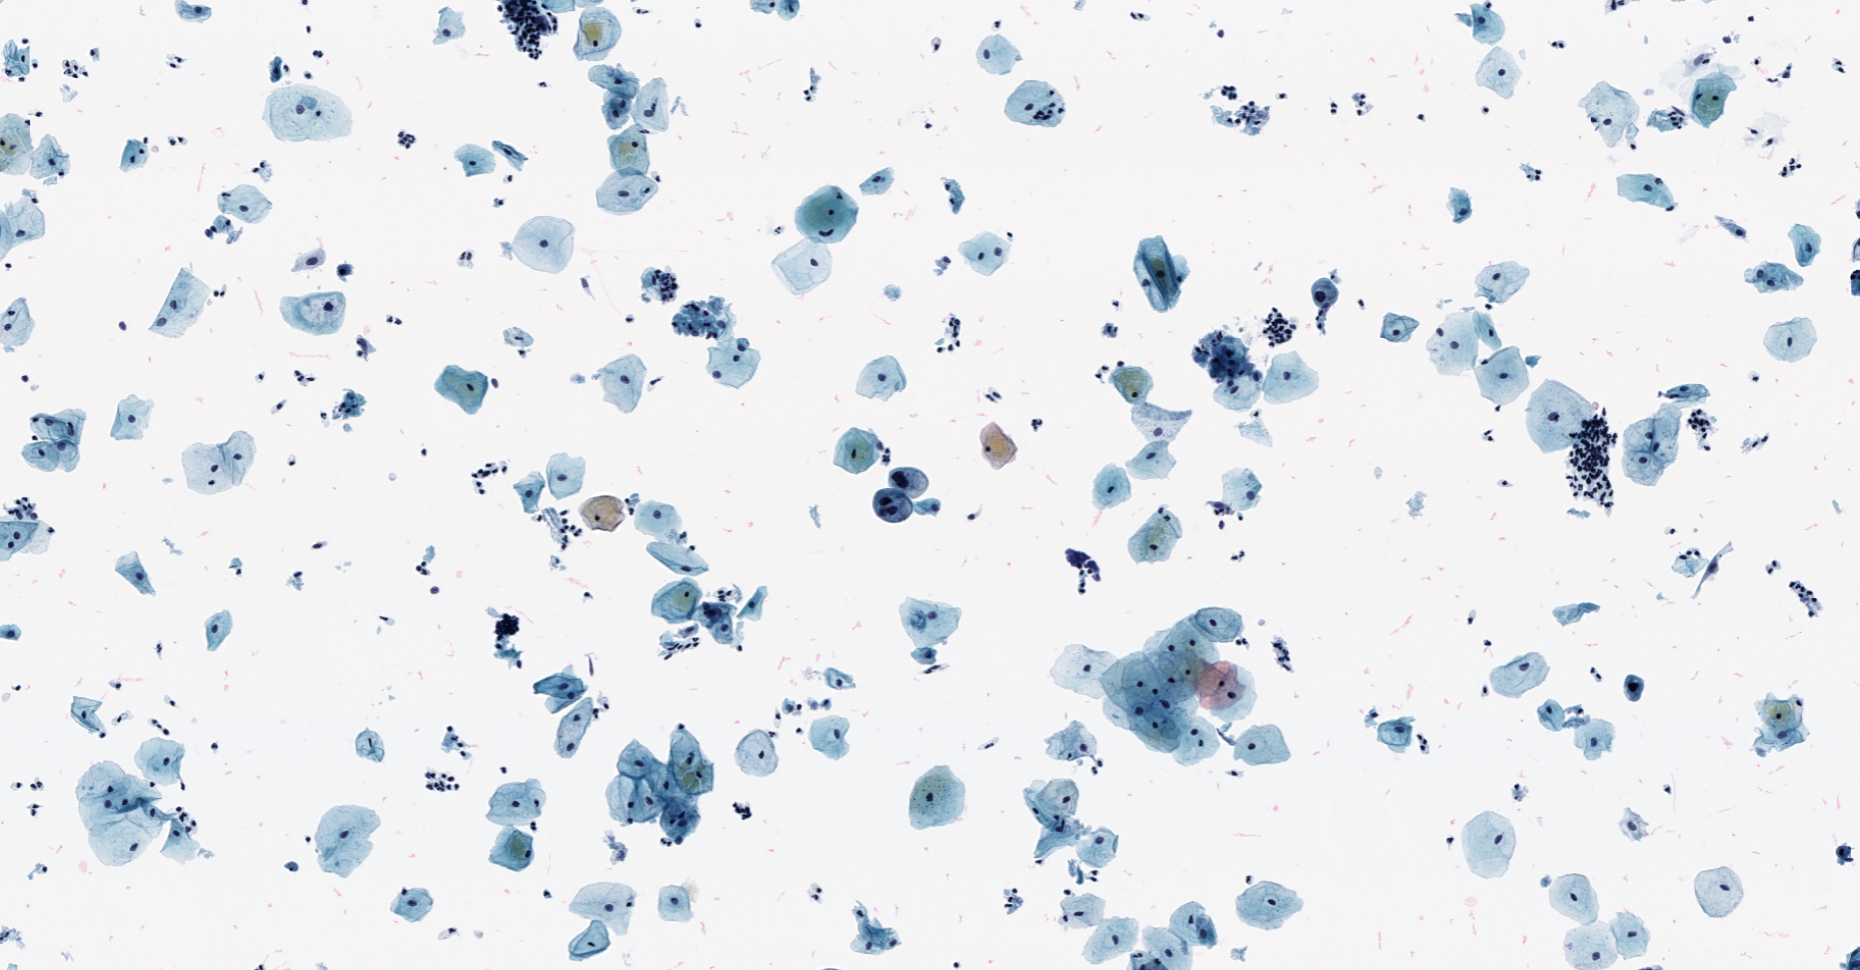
Gynecologic cytology (Pap test).
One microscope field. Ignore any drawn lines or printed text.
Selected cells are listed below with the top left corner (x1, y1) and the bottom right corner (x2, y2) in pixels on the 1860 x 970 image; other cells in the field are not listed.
1. High-grade squamous intraepithelial lesion (HSIL): x1=813, y1=416, x2=988, y2=554